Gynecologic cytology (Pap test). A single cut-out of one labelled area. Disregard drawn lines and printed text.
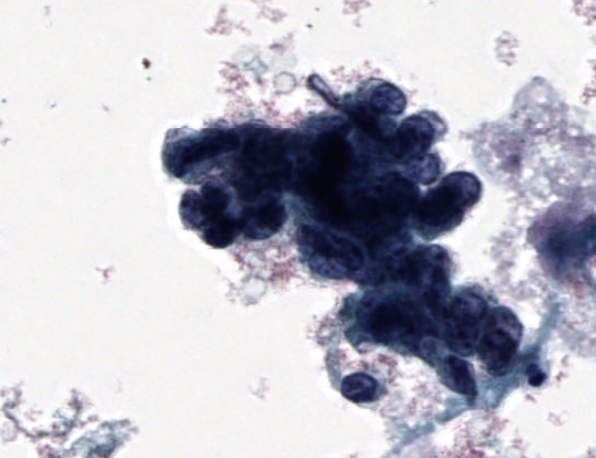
Read as adenocarcinoma, not otherwise specified.